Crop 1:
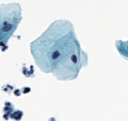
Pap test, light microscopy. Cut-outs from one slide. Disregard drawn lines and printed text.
Finding: intermediate squamous cell(s)
Category: normal cellular component
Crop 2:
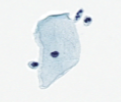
Finding: superficial squamous cell(s)
Category: normal cellular component
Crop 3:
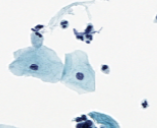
Finding: intermediate squamous cell(s)
Category: normal cellular component
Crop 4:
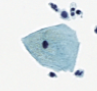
Finding: intermediate squamous cell(s)
Category: normal cellular component